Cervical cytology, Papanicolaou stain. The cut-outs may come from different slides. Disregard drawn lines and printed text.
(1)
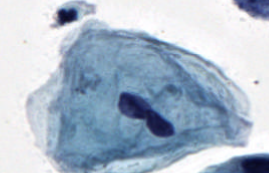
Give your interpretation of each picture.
Interpretation: intermediate squamous cell(s).
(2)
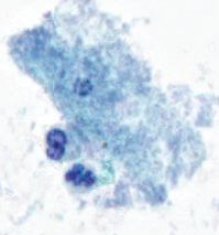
Seen here: Gardnerella vaginalis (category: organism).
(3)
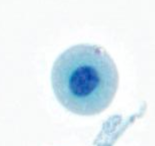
Seen here: parabasal cell(s) (category: normal cellular component).